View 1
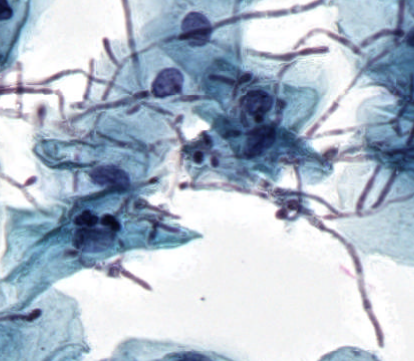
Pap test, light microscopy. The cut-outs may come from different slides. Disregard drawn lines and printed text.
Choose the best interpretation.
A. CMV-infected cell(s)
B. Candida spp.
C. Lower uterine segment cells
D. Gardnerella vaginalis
B. Candida spp.
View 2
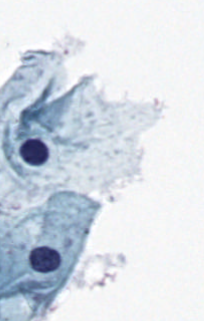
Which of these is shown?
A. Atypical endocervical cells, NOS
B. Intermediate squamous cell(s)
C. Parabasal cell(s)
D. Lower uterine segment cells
B. Intermediate squamous cell(s)
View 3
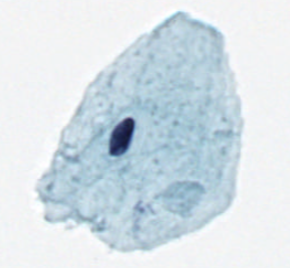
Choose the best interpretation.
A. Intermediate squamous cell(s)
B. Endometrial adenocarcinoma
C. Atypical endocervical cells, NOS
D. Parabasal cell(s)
A. Intermediate squamous cell(s)